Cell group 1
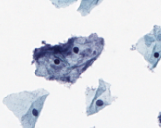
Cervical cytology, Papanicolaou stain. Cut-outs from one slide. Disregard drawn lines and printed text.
Seen here: Gardnerella vaginalis (category: organism).
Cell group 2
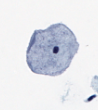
Gardnerella vaginalis.
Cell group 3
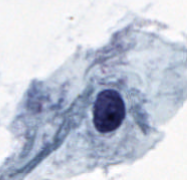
Intermediate squamous cell(s). Category: normal cellular component.
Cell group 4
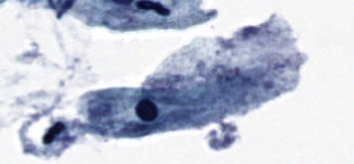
Seen here: intermediate squamous cell(s) (category: normal cellular component).
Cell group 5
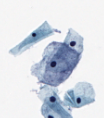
The finding here is Gardnerella vaginalis.